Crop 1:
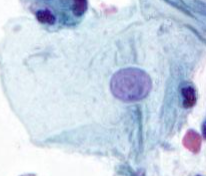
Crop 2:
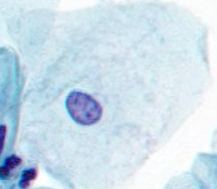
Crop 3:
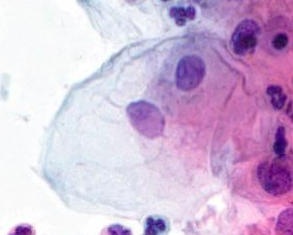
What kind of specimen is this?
Papanicolaou-stained cervical cytology.
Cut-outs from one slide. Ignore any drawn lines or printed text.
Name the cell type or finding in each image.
Crop 1: intermediate squamous cell(s)
Crop 2: intermediate squamous cell(s)
Crop 3: intermediate squamous cell(s)